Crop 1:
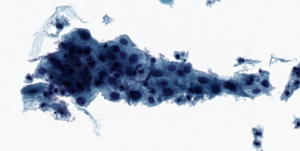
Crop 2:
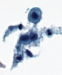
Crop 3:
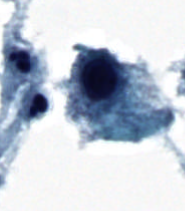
Gynecologic cytology (Pap test).
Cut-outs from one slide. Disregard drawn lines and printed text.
Crop 1: parabasal cell(s)
Crop 2: parabasal cell(s)
Crop 3: atypical squamous cells, cannot exclude HSIL (ASC-H)